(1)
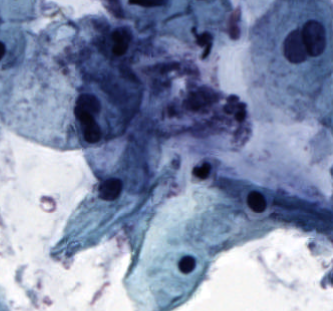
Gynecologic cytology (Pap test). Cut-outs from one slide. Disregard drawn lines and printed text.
Finding: intermediate squamous cell(s)
Category: normal cellular component
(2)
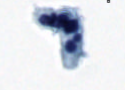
Finding: polymorphonuclear neutrophil(s)
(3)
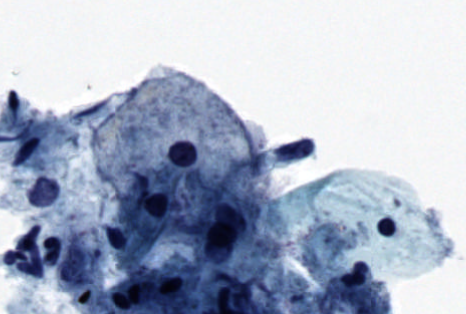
Finding: Gardnerella vaginalis (shift in flora suggestive of bacterial vaginosis)
Category: organism
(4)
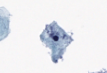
Finding: Gardnerella vaginalis (shift in flora suggestive of bacterial vaginosis)
Category: organism
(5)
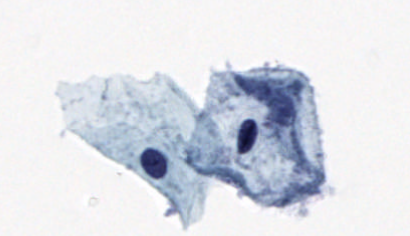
Finding: intermediate squamous cell(s)
Category: normal cellular component